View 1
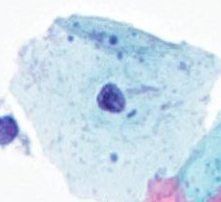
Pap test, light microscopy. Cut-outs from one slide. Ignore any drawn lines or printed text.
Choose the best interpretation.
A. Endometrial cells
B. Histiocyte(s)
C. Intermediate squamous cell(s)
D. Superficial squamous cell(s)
C. Intermediate squamous cell(s)
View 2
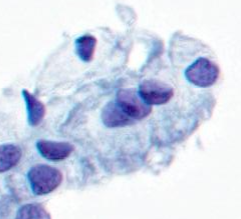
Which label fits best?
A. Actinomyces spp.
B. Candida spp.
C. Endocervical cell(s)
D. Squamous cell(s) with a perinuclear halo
C. Endocervical cell(s)